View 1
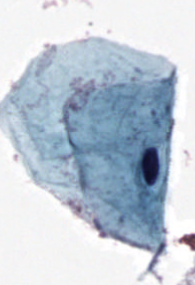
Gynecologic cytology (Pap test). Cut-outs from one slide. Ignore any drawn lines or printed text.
This shows intermediate squamous cell(s).
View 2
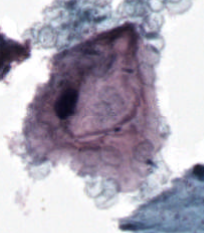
Read as superficial squamous cell(s).
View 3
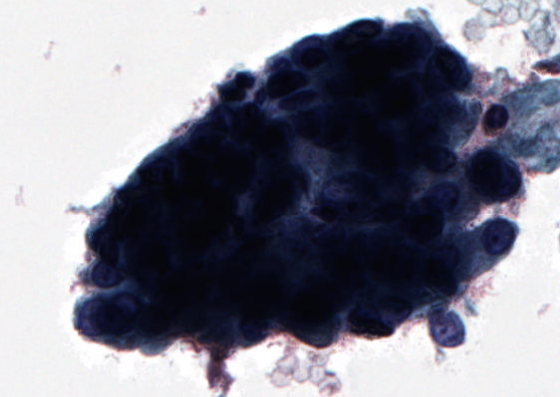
Interpretation: atypical glandular cells, NOS.
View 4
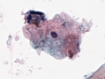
Seen here: superficial squamous cell(s) (category: normal cellular component).
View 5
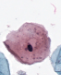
Seen here: superficial squamous cell(s) (category: normal cellular component).
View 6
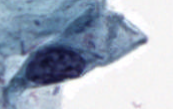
This shows squamous cell(s) with repair.
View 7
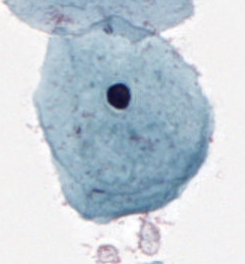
Read as intermediate squamous cell(s).
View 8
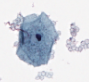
The finding here is intermediate squamous cell(s).